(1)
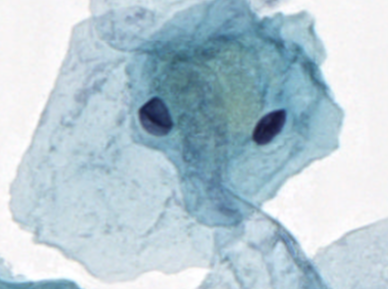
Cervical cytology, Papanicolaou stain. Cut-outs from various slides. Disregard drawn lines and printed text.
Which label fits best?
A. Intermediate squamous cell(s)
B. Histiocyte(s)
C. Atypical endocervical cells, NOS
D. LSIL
A. Intermediate squamous cell(s)
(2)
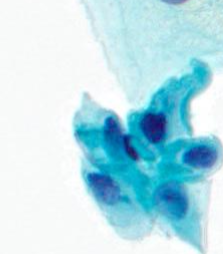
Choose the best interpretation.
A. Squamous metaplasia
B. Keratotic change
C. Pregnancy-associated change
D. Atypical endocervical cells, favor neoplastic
A. Squamous metaplasia
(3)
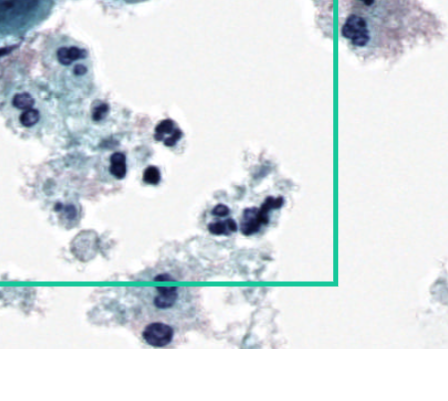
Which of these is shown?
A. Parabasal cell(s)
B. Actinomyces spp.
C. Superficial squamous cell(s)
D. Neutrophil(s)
D. Neutrophil(s)